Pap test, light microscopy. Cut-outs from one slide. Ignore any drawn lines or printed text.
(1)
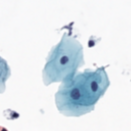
Finding: intermediate squamous cell(s)
Category: normal cellular component
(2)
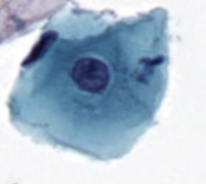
Finding: intermediate squamous cell(s)
Category: normal cellular component
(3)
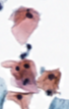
Finding: superficial squamous cell(s)
Category: normal cellular component